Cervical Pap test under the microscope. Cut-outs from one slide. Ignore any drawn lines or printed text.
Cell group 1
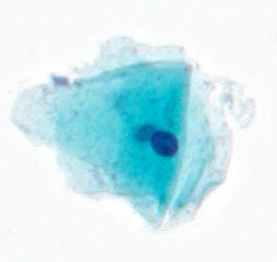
Finding: intermediate squamous cell(s)
Category: normal cellular component
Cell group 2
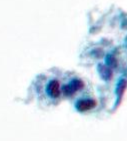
Finding: polymorphonuclear neutrophil(s)